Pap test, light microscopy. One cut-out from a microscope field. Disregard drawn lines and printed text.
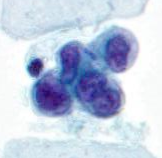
Endometrial cells.